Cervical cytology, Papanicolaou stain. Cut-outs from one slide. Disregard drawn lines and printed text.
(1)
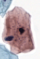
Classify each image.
This shows superficial squamous cell(s).
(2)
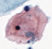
The finding here is superficial squamous cell(s).
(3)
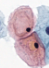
Interpretation: superficial squamous cell(s).
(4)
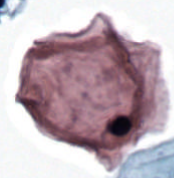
Superficial squamous cell(s). Category: normal cellular component.